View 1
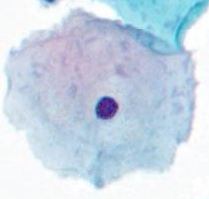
Pap test, light microscopy.
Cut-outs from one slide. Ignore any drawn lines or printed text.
Superficial squamous cell(s). Category: normal cellular component.
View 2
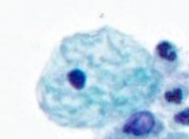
Interpretation: superficial squamous cell(s).